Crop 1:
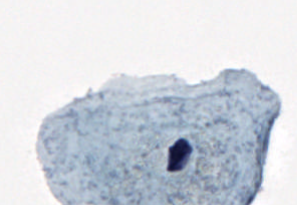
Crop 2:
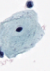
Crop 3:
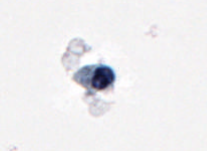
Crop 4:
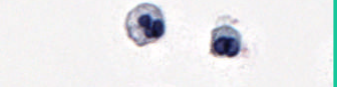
Cervical cytology, Papanicolaou stain.
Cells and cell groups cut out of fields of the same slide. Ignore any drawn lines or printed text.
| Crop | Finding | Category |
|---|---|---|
| 1 | intermediate squamous cell(s) | normal cellular component |
| 2 | intermediate squamous cell(s) | normal cellular component |
| 3 | neutrophil(s) | - |
| 4 | neutrophil(s) | - |